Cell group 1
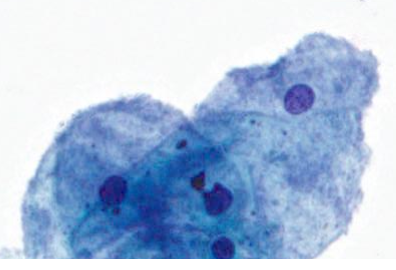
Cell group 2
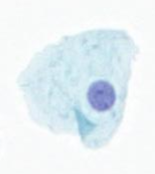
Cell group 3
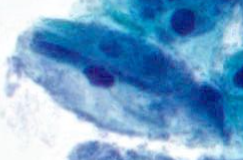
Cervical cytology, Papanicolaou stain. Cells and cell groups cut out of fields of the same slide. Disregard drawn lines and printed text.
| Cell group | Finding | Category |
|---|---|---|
| 1 | shift in flora suggestive of bacterial vaginosis | organism |
| 2 | intermediate squamous cell(s) | normal cellular component |
| 3 | shift in flora suggestive of bacterial vaginosis | organism |